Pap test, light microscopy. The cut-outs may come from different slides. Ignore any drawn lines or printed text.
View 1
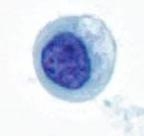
Interpretation: ASC-H.
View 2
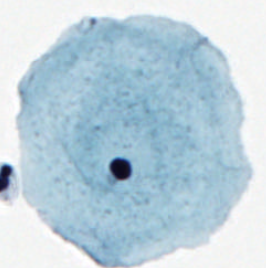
Seen here: superficial squamous cell(s) (category: normal cellular component).
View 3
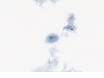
Seen here: Trichomonas vaginalis (category: organism).
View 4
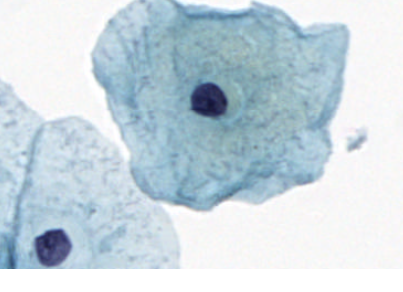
The finding here is intermediate squamous cell(s).
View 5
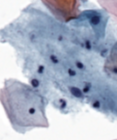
Interpretation: neutrophil(s).
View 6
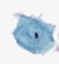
Seen here: superficial squamous cell(s) (category: normal cellular component).